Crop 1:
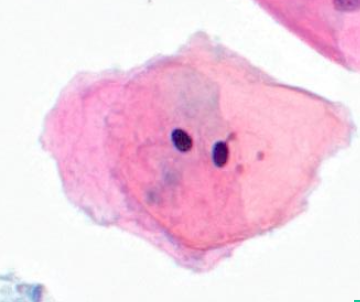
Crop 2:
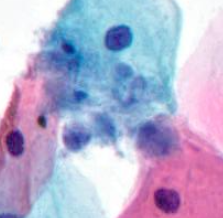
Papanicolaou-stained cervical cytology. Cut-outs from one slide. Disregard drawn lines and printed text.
{"crop_1": "superficial squamous cell(s)", "crop_2": "Trichomonas vaginalis"}